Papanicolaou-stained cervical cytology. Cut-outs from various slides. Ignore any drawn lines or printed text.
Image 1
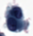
Atypical glandular cells, not otherwise specified (AGC-NOS).
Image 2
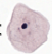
Seen here: superficial squamous cell(s) (category: normal cellular component).
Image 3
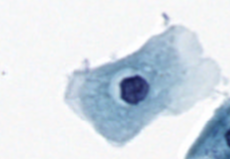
This shows intermediate squamous cell(s).
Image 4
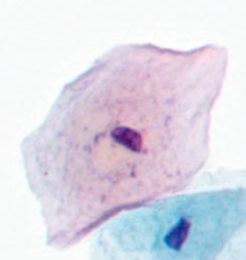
Interpretation: superficial squamous cell(s).